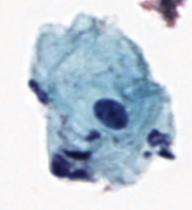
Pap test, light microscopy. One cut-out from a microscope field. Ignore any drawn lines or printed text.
Finding: intermediate squamous cell(s)
Category: normal cellular component